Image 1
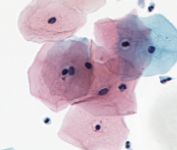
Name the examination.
Pap test, light microscopy.
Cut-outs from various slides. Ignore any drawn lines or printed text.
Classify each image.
Read as superficial squamous cell(s).
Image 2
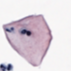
Read as superficial squamous cell(s).
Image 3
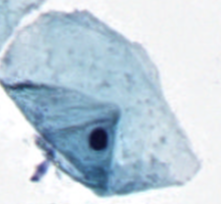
Superficial squamous cell(s).
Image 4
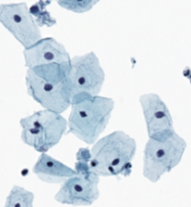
Interpretation: superficial squamous cell(s).